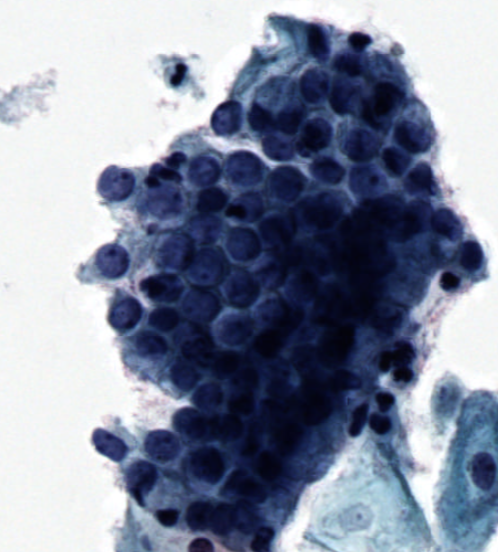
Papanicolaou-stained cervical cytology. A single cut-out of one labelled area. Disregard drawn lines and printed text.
Finding: endocervical glandular cell(s)
Category: normal cellular component